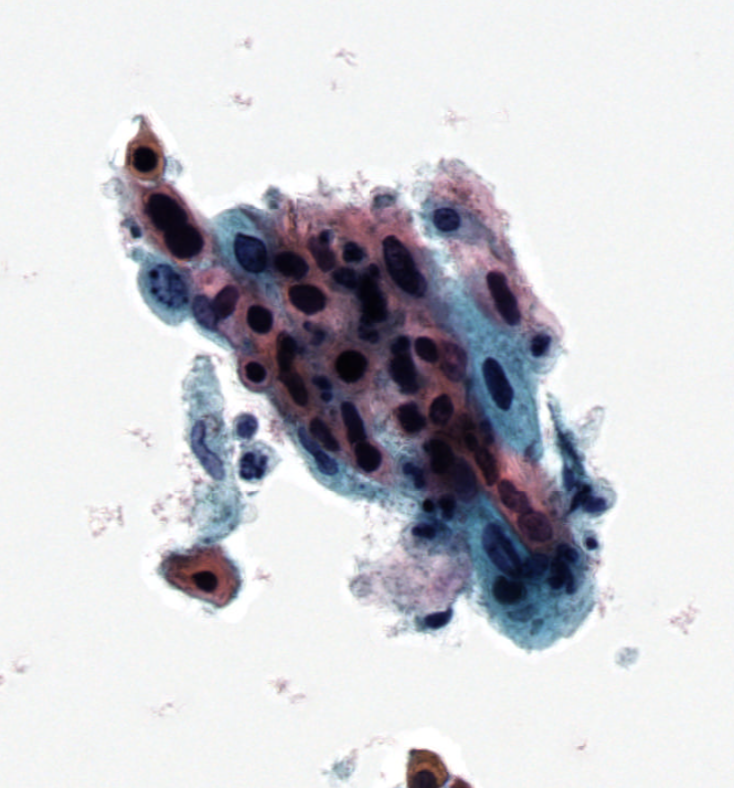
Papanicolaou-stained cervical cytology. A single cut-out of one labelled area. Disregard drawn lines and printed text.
{"finding": "squamous cell carcinoma", "category": "epithelial cell abnormality, squamous"}